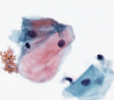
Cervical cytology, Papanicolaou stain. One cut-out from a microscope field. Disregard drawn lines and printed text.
{"finding": "keratotic change", "category": "non-neoplastic finding"}